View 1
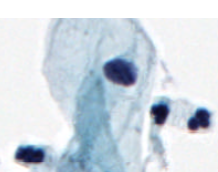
Gynecologic cytology (Pap test).
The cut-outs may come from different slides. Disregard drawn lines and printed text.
{"finding": "superficial squamous cell(s)", "category": "normal cellular component"}
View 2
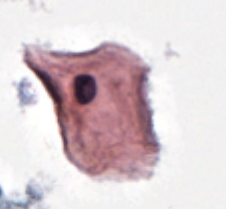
{"finding": "superficial squamous cell(s)", "category": "normal cellular component"}
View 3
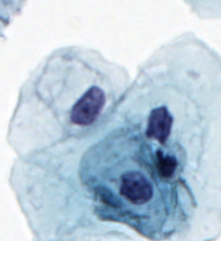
{"finding": "intermediate squamous cell(s)", "category": "normal cellular component"}
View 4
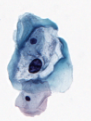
{"finding": "LSIL", "category": "epithelial cell abnormality, squamous"}